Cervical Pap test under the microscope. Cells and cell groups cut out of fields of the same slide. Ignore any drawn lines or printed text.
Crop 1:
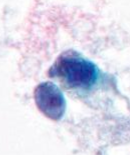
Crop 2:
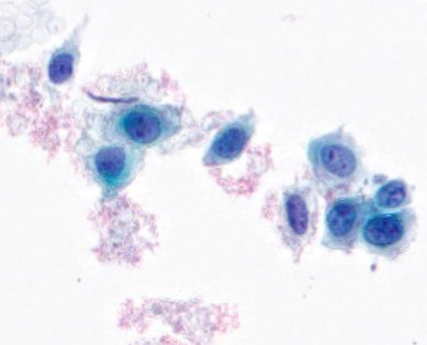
Crop 1: high-grade squamous intraepithelial lesion (HSIL)
Crop 2: high-grade squamous intraepithelial lesion (HSIL)